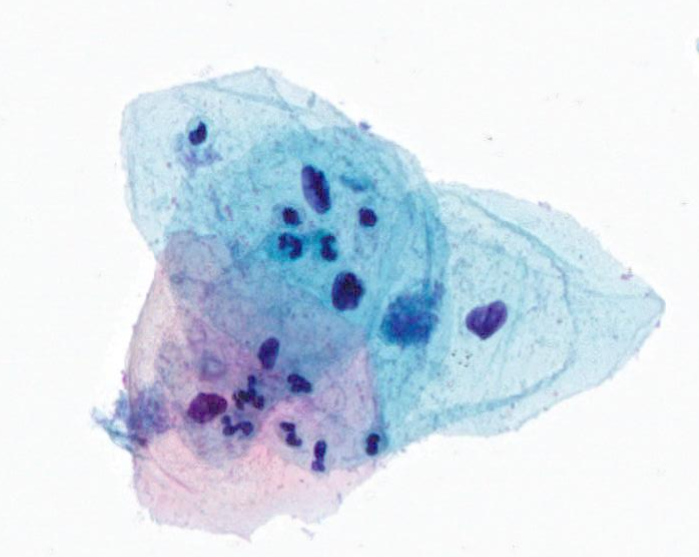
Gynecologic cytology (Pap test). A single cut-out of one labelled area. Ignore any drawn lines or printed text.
Interpretation: intermediate squamous cell(s).